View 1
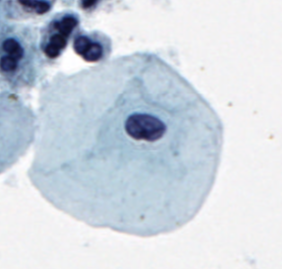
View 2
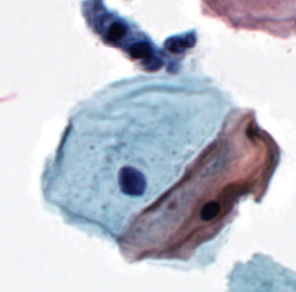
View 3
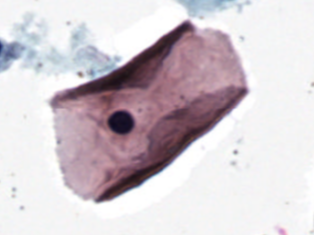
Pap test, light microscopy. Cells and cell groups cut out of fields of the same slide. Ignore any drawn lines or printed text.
View 1: intermediate squamous cell(s)
View 2: superficial squamous cell(s)
View 3: superficial squamous cell(s)